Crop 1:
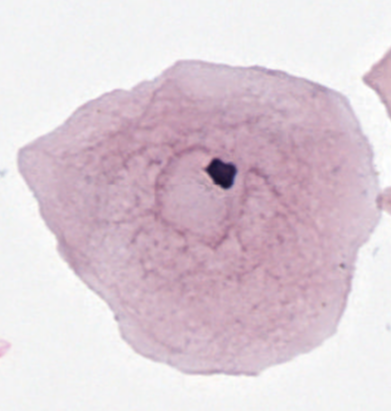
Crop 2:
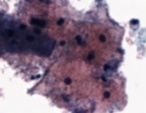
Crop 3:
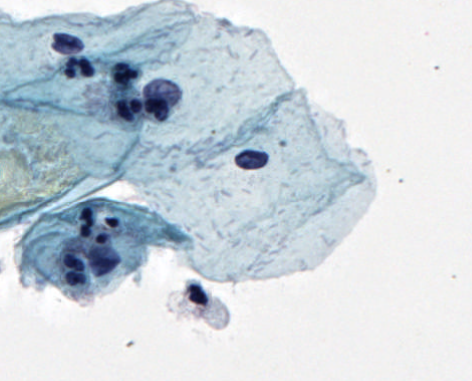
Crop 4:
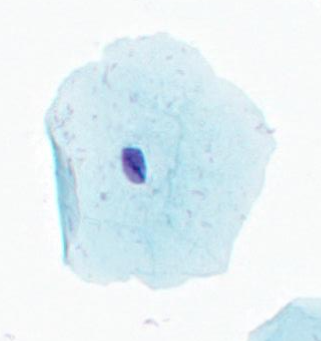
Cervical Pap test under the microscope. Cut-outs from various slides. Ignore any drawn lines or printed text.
Crop 1: superficial squamous cell(s)
Crop 2: Gardnerella vaginalis (shift in flora suggestive of bacterial vaginosis)
Crop 3: intermediate squamous cell(s)
Crop 4: intermediate squamous cell(s)